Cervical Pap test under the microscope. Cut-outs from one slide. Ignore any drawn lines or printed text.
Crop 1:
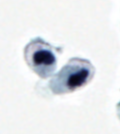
Finding: neutrophil(s)
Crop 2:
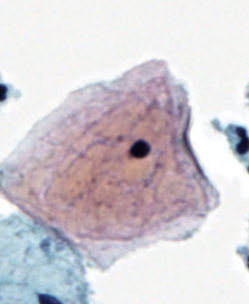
Finding: superficial squamous cell(s)
Category: normal cellular component
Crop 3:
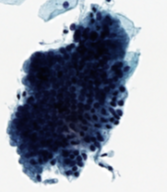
Finding: endocervical glandular cell(s)
Category: normal cellular component